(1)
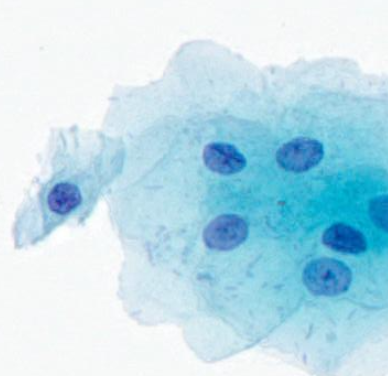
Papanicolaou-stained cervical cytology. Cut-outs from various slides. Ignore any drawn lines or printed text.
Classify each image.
Intermediate squamous cell(s). Category: normal cellular component.
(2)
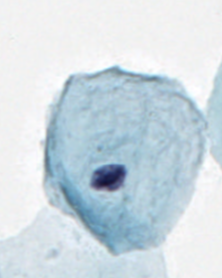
Read as intermediate squamous cell(s).
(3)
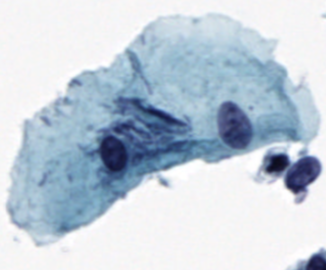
Seen here: intermediate squamous cell(s) (category: normal cellular component).